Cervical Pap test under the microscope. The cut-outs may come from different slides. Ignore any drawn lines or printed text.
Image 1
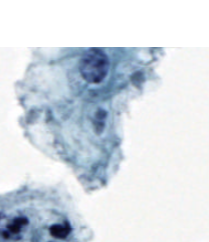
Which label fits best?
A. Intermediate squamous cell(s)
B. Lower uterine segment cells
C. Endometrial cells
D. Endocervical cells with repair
A. Intermediate squamous cell(s)
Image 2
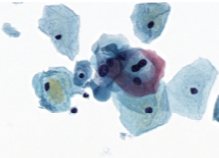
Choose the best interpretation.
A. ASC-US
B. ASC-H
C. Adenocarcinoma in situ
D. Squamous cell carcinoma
A. ASC-US
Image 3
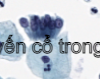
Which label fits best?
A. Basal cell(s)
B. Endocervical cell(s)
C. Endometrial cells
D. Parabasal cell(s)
B. Endocervical cell(s)